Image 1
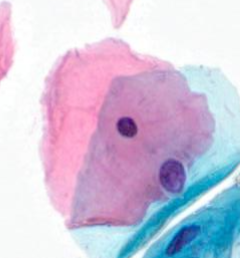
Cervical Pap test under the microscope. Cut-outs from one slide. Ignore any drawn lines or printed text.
Superficial squamous cell(s).
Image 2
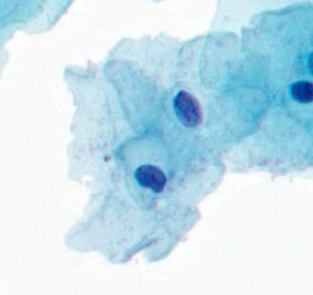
Read as intermediate squamous cell(s).
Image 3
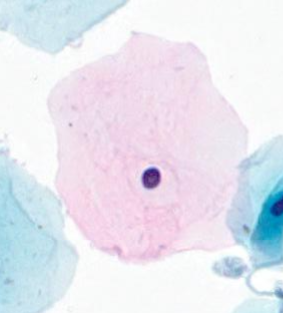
Superficial squamous cell(s). Category: normal cellular component.
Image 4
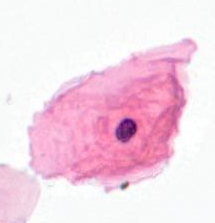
Superficial squamous cell(s). Category: normal cellular component.
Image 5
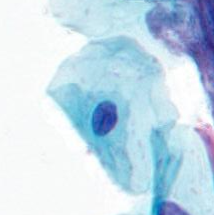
Intermediate squamous cell(s).
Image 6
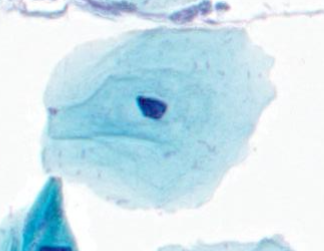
The finding here is superficial squamous cell(s).
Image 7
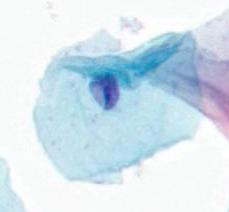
Seen here: intermediate squamous cell(s) (category: normal cellular component).
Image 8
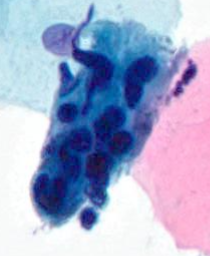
This shows endocervical glandular cell(s).